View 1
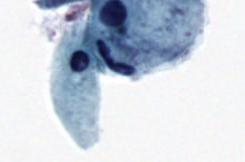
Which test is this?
Papanicolaou-stained cervical cytology.
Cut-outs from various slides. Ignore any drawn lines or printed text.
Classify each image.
Interpretation: intermediate squamous cell(s).
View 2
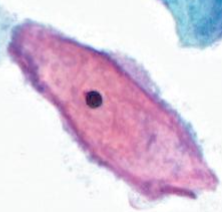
Superficial squamous cell(s).
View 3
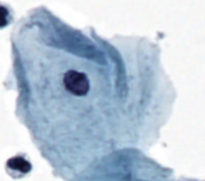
Read as intermediate squamous cell(s).
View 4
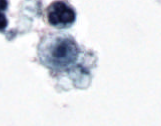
Interpretation: Trichomonas vaginalis.